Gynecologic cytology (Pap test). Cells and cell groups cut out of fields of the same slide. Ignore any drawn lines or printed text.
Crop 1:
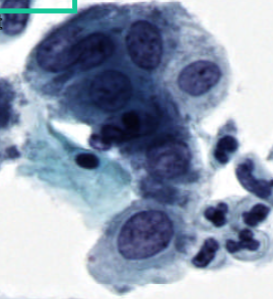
ASC-H.
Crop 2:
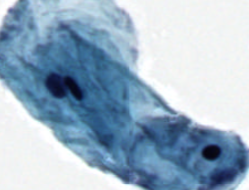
This shows superficial squamous cell(s).
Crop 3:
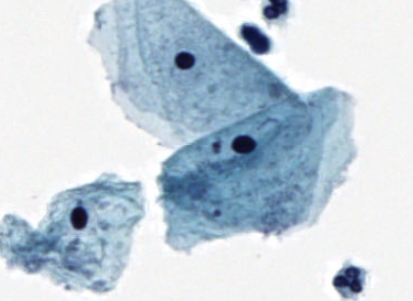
Read as intermediate squamous cell(s).
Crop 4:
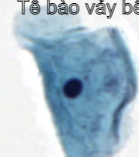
Superficial squamous cell(s).
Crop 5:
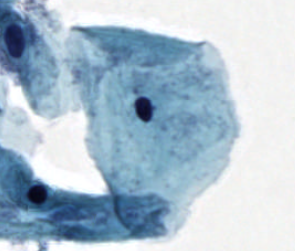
Interpretation: superficial squamous cell(s).
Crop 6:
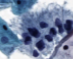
Endocervical cell(s). Category: normal cellular component.
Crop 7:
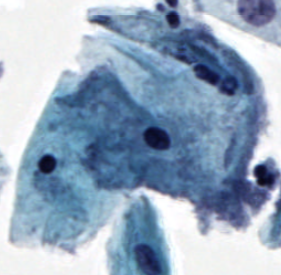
Intermediate squamous cell(s).
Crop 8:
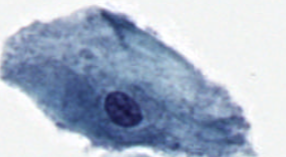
The finding here is intermediate squamous cell(s).